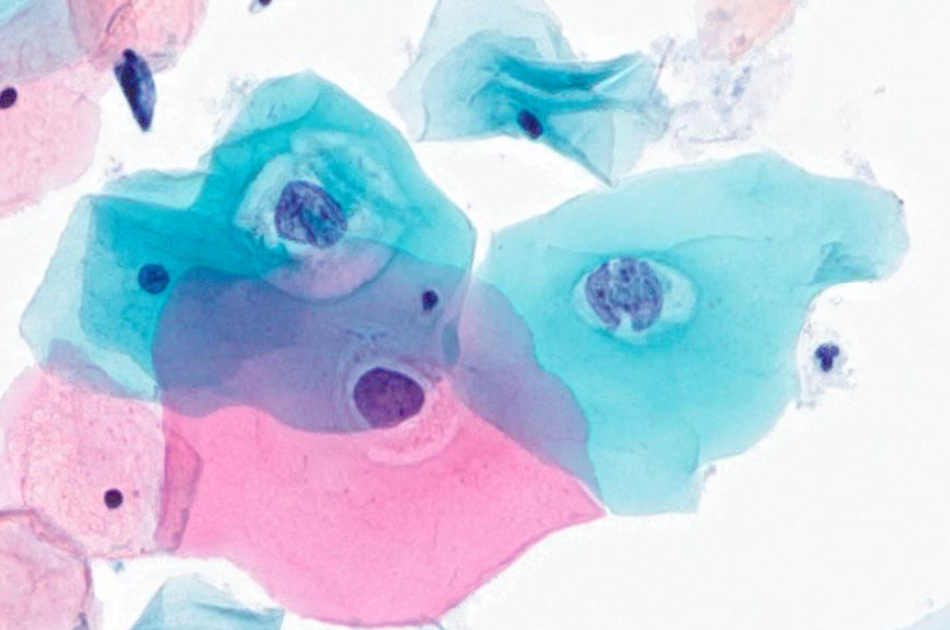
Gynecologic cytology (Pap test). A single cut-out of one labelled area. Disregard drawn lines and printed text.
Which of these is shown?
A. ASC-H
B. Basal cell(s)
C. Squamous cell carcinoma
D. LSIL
D. LSIL